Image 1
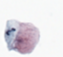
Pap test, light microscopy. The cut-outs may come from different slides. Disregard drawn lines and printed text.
Finding: superficial squamous cell(s)
Category: normal cellular component
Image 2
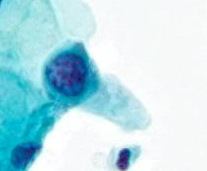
Finding: low-grade squamous intraepithelial lesion (LSIL)
Category: epithelial cell abnormality, squamous
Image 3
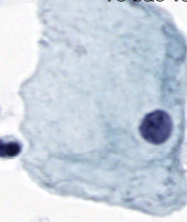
Finding: intermediate squamous cell(s)
Category: normal cellular component